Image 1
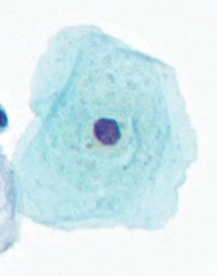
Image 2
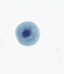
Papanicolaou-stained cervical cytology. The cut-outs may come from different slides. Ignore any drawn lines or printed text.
Image 1: intermediate squamous cell(s)
Image 2: parabasal cell(s)